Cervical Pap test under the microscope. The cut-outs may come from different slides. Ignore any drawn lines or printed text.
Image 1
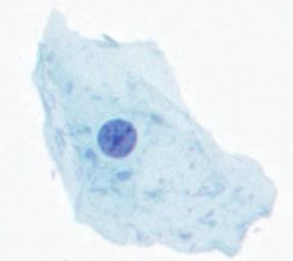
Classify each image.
Read as intermediate squamous cell(s).
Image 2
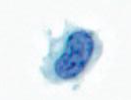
This shows histiocyte(s).
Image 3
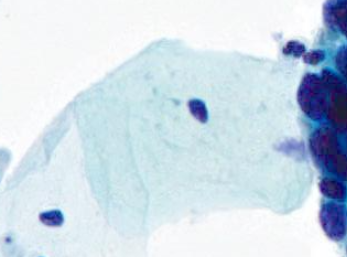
This shows superficial squamous cell(s).
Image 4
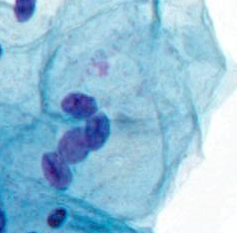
The finding here is intermediate squamous cell(s).
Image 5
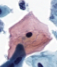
Superficial squamous cell(s).
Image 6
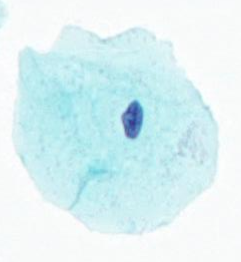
Seen here: intermediate squamous cell(s) (category: normal cellular component).
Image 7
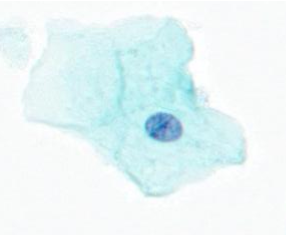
Intermediate squamous cell(s). Category: normal cellular component.
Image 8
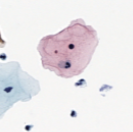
The finding here is superficial squamous cell(s).